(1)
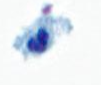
Gynecologic cytology (Pap test).
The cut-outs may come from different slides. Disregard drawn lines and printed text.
Neutrophil(s).
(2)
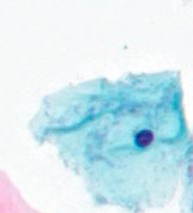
Read as superficial squamous cell(s).
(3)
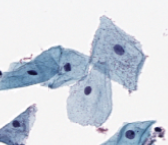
Intermediate squamous cell(s). Category: normal cellular component.
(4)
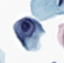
Interpretation: atypical squamous cells of undetermined significance (ASC-US).
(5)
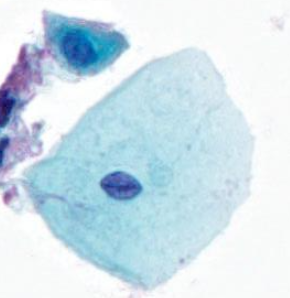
Seen here: intermediate squamous cell(s) (category: normal cellular component).